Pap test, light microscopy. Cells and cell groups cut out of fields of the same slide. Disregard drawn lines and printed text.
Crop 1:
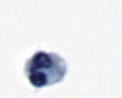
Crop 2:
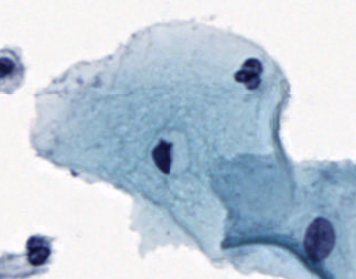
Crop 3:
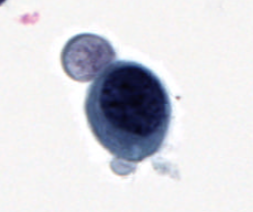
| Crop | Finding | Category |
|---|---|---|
| 1 | polymorphonuclear neutrophil(s) | - |
| 2 | superficial squamous cell(s) | normal cellular component |
| 3 | atypical squamous cells, cannot exclude HSIL (ASC-H) | epithelial cell abnormality, squamous |